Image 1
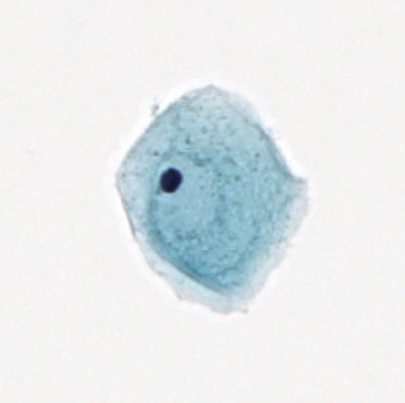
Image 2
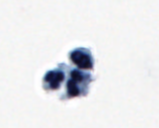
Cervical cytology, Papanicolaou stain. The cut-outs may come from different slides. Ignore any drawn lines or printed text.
{"image_1": "superficial squamous cell(s)", "image_2": "neutrophil(s)"}